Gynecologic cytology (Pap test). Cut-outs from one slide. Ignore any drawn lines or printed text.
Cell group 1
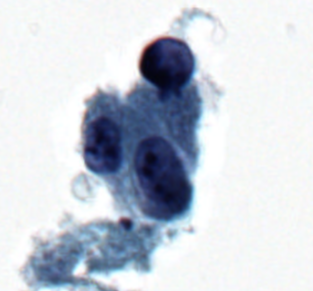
Finding: atypical endocervical cells, NOS
Category: epithelial cell abnormality, glandular
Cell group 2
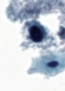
Finding: atypical glandular cells, NOS
Category: epithelial cell abnormality, glandular
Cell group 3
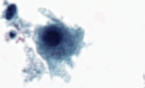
Finding: intermediate squamous cell(s)
Category: normal cellular component
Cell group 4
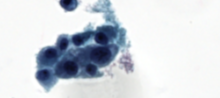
Finding: atypical endocervical cells, NOS
Category: epithelial cell abnormality, glandular
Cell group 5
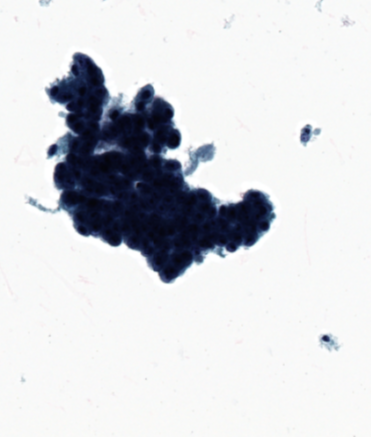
Finding: endometrial cells
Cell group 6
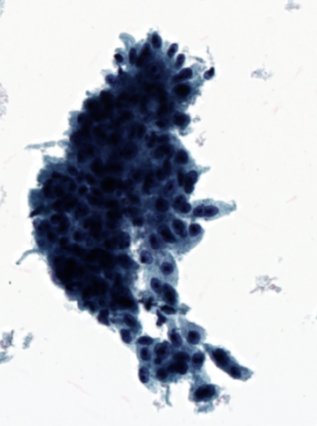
Finding: endocervical cell(s)
Category: normal cellular component
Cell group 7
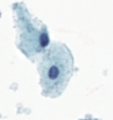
Finding: intermediate squamous cell(s)
Category: normal cellular component
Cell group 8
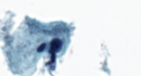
Finding: atypical squamous cells, cannot exclude HSIL (ASC-H)
Category: epithelial cell abnormality, squamous